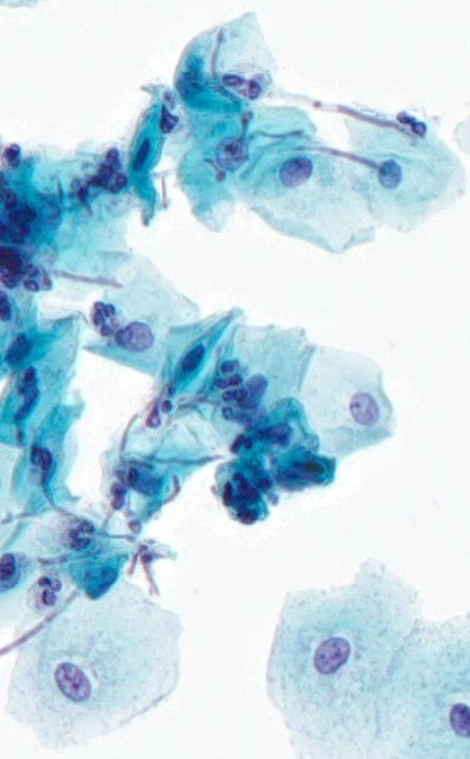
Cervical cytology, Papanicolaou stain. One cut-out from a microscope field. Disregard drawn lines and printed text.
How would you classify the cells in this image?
Candida spp.